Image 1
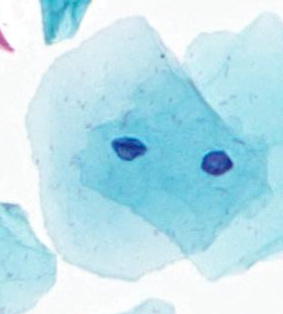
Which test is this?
Cervical cytology, Papanicolaou stain.
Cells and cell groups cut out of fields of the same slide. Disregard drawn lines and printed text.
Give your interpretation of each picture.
Intermediate squamous cell(s). Category: normal cellular component.
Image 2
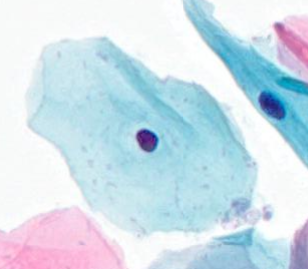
This shows superficial squamous cell(s).
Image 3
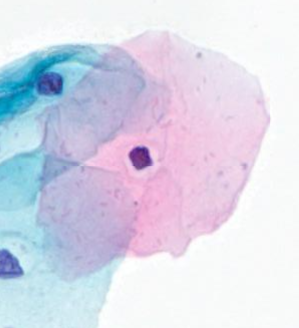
Interpretation: superficial squamous cell(s).
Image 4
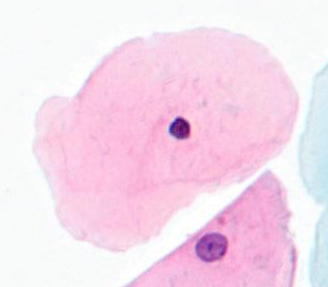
Superficial squamous cell(s). Category: normal cellular component.